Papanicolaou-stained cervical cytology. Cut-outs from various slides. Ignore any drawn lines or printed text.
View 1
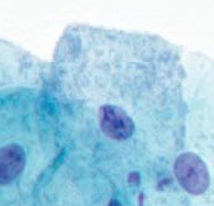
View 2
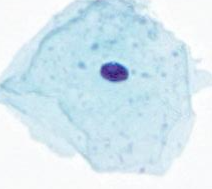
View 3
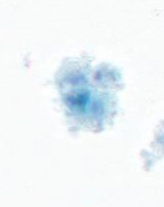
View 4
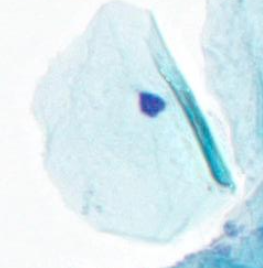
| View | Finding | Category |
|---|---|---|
| 1 | shift in flora suggestive of bacterial vaginosis | organism |
| 2 | superficial squamous cell(s) | normal cellular component |
| 3 | Trichomonas vaginalis | organism |
| 4 | superficial squamous cell(s) | normal cellular component |